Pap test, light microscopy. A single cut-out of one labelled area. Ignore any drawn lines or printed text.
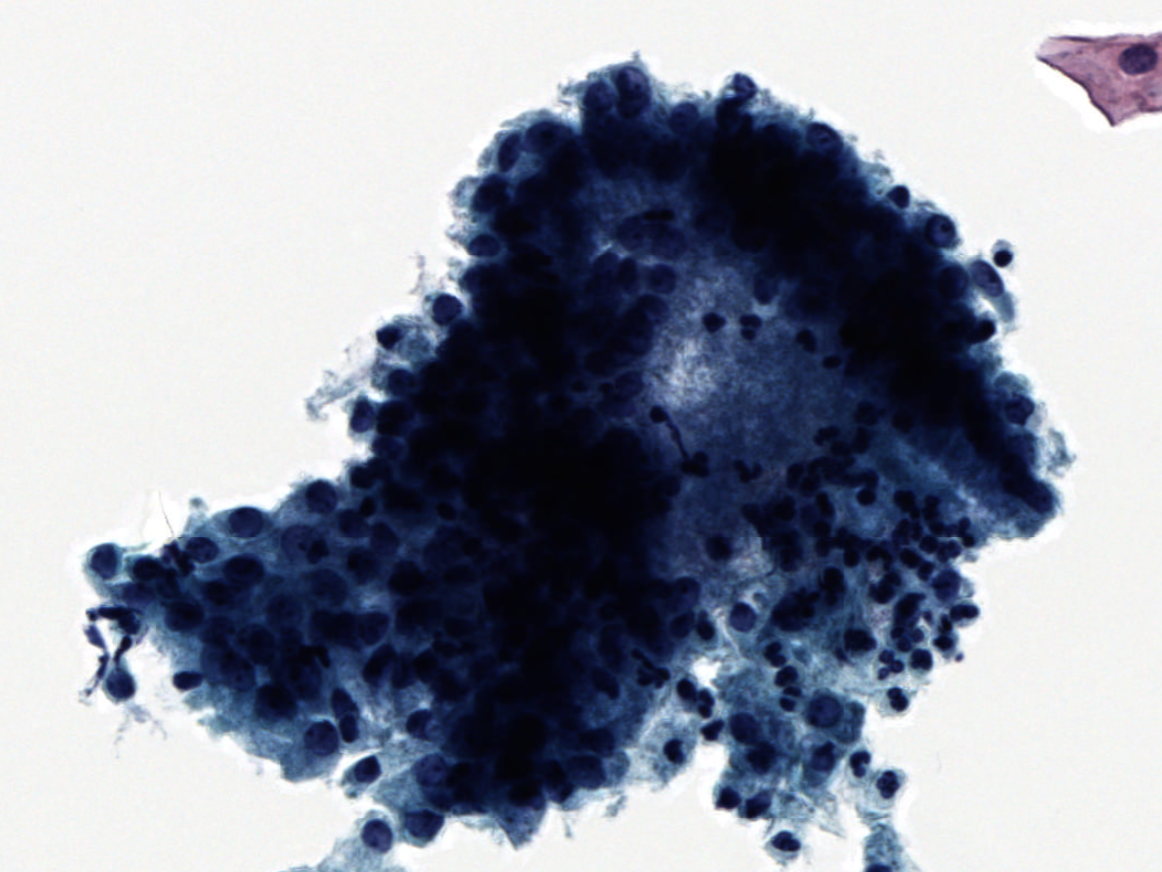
Read as endometrial cells.